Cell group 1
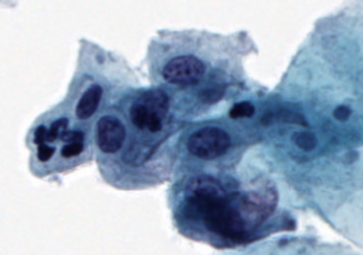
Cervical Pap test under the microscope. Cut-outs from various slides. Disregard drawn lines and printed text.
Squamous metaplasia.
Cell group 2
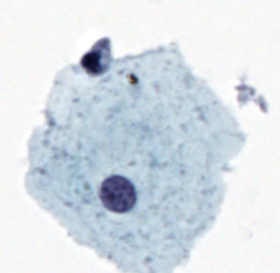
Seen here: intermediate squamous cell(s) (category: normal cellular component).
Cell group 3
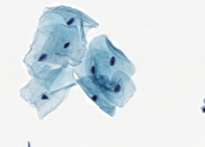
Seen here: intermediate squamous cell(s) (category: normal cellular component).
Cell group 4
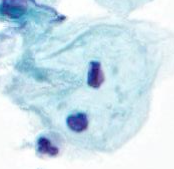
Interpretation: intermediate squamous cell(s).
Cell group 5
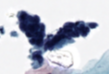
Interpretation: endocervical cell(s).